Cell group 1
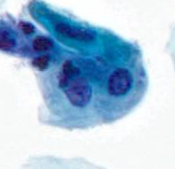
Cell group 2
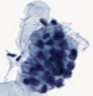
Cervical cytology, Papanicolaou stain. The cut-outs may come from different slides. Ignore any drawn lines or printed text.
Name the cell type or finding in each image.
Cell group 1: squamous metaplasia
Cell group 2: endocervical cell(s)